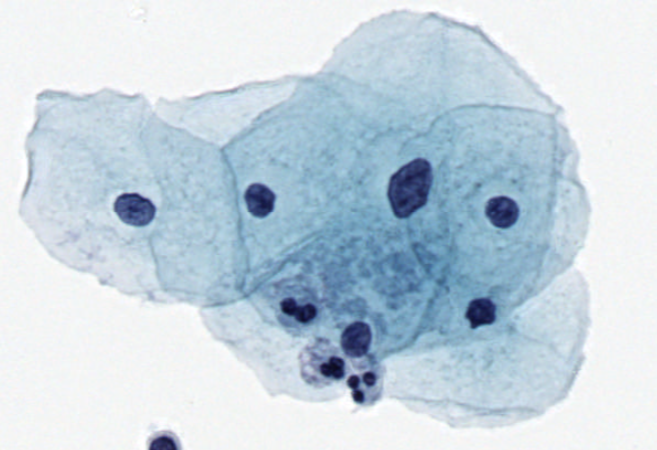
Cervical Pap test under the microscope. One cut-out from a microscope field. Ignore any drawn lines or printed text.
Read as intermediate squamous cell(s).